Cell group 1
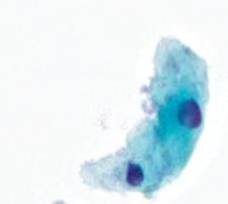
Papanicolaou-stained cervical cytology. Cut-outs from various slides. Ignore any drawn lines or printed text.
Interpretation: intermediate squamous cell(s).
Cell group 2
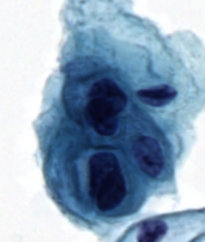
Seen here: low-grade squamous intraepithelial lesion (LSIL) (category: epithelial cell abnormality, squamous).
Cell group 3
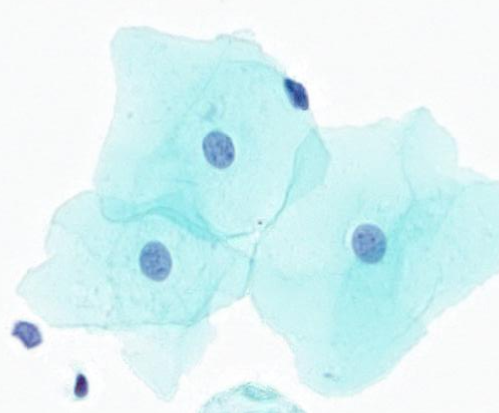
Intermediate squamous cell(s).
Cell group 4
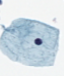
Intermediate squamous cell(s).
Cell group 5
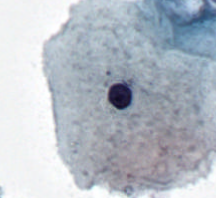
This shows superficial squamous cell(s).